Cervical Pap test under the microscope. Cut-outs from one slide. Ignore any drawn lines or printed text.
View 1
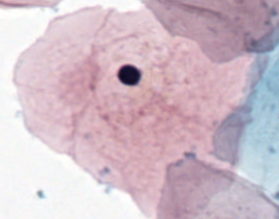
This shows superficial squamous cell(s).
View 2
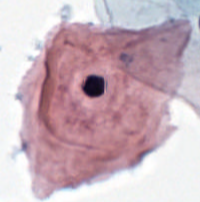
Read as superficial squamous cell(s).
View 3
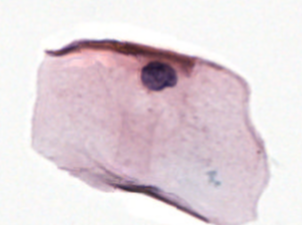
This shows superficial squamous cell(s).
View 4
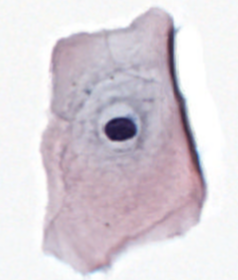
Read as superficial squamous cell(s).
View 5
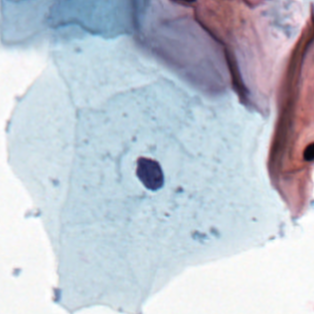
This shows intermediate squamous cell(s).